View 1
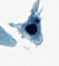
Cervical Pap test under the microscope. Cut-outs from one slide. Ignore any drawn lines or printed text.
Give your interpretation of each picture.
This shows low-grade squamous intraepithelial lesion (LSIL).
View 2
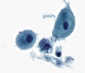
This shows parabasal cell(s).
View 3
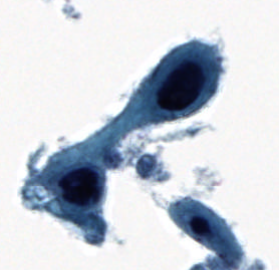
Interpretation: squamous metaplasia.
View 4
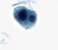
Parabasal cell(s). Category: normal cellular component.
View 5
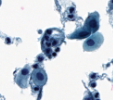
This shows squamous metaplasia.